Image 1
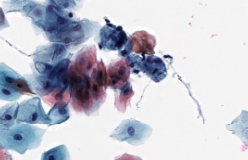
Cervical cytology, Papanicolaou stain.
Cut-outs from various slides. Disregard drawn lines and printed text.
Finding: fungal organisms morphologically consistent with Candida spp.
Category: organism
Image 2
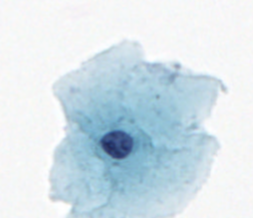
Finding: intermediate squamous cell(s)
Category: normal cellular component
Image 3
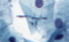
Finding: fungal organisms morphologically consistent with Candida spp.
Category: organism
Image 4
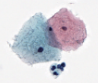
Finding: superficial squamous cell(s)
Category: normal cellular component
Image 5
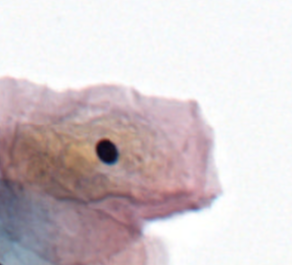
Finding: superficial squamous cell(s)
Category: normal cellular component
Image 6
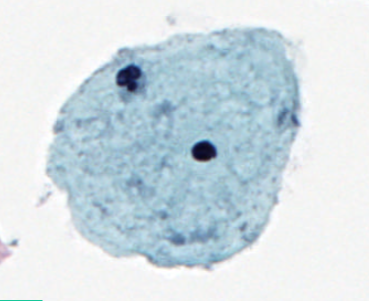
Finding: superficial squamous cell(s)
Category: normal cellular component